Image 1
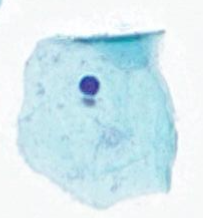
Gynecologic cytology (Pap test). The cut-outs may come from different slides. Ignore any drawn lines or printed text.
{"finding": "superficial squamous cell(s)", "category": "normal cellular component"}
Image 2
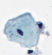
{"finding": "intermediate squamous cell(s)", "category": "normal cellular component"}
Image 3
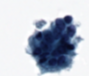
{"finding": "endocervical cell(s)", "category": "normal cellular component"}
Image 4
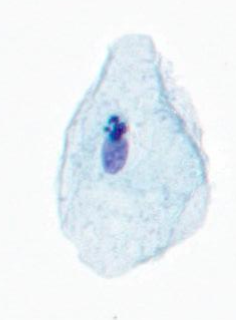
{"finding": "intermediate squamous cell(s)", "category": "normal cellular component"}
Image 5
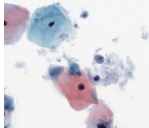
{"finding": "Trichomonas vaginalis", "category": "organism"}